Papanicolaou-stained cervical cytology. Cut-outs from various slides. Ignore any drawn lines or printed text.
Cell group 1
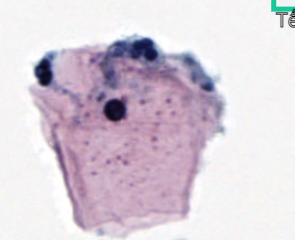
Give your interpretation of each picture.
Seen here: superficial squamous cell(s) (category: normal cellular component).
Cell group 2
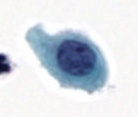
Read as ASC-H.
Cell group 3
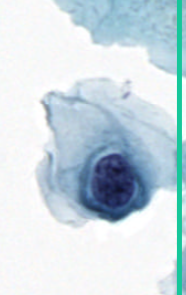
LSIL.
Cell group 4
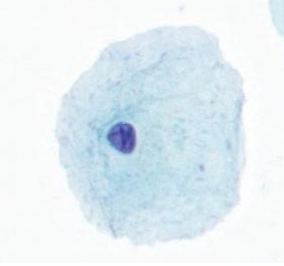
The finding here is intermediate squamous cell(s).
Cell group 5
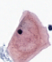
Superficial squamous cell(s). Category: normal cellular component.